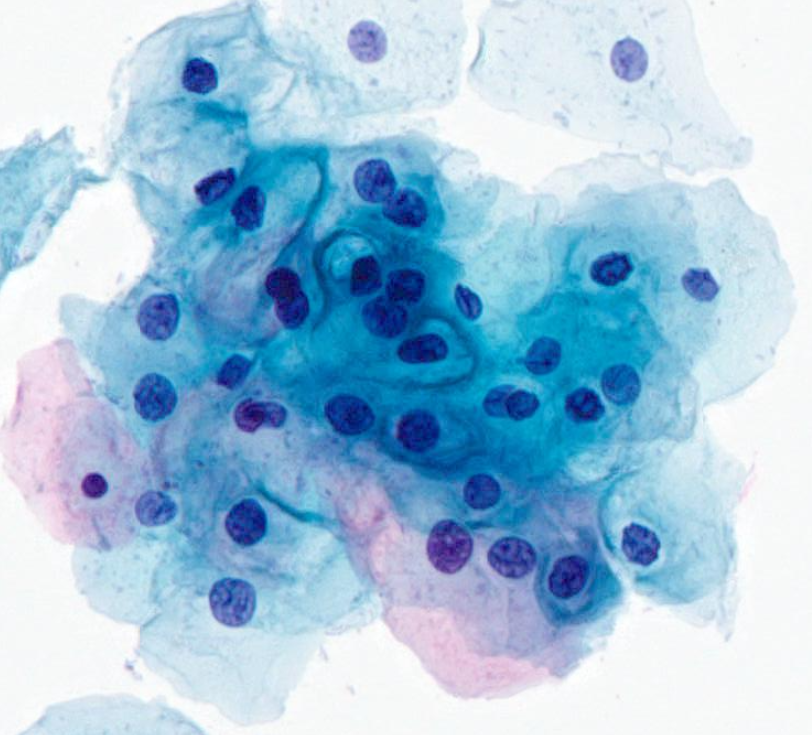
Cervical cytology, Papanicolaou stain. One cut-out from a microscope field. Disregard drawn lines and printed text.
Seen here: ASC-US (category: epithelial cell abnormality, squamous).